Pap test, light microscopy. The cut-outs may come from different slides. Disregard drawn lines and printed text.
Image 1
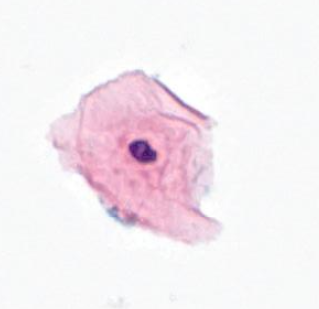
Finding: superficial squamous cell(s)
Category: normal cellular component
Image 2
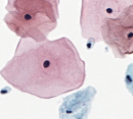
Finding: superficial squamous cell(s)
Category: normal cellular component
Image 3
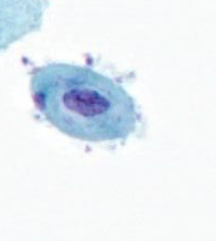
Finding: ASC-H
Category: epithelial cell abnormality, squamous
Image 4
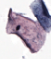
Finding: superficial squamous cell(s)
Category: normal cellular component
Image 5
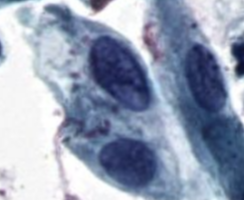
Finding: ASC-H
Category: epithelial cell abnormality, squamous